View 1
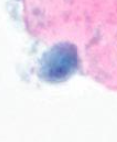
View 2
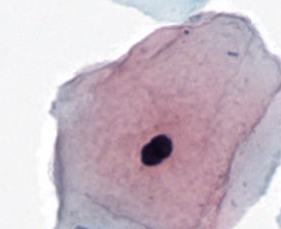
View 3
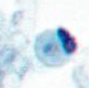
Cervical Pap test under the microscope.
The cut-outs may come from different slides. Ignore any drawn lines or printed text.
View 1: Trichomonas vaginalis
View 2: superficial squamous cell(s)
View 3: Trichomonas vaginalis